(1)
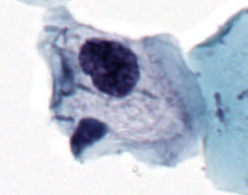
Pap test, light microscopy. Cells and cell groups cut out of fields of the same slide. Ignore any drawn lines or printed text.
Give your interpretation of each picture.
Seen here: low-grade squamous intraepithelial lesion (LSIL) (category: epithelial cell abnormality, squamous).
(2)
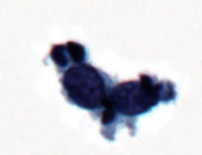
Interpretation: HSIL.
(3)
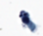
Read as endocervical glandular cell(s).